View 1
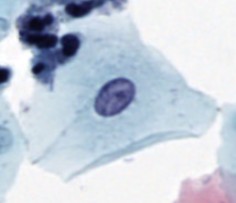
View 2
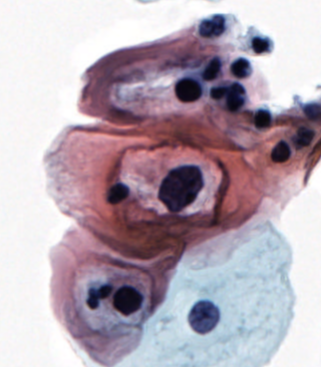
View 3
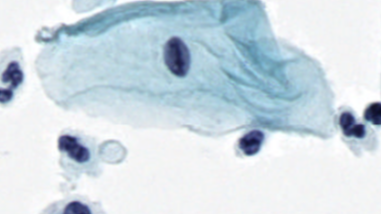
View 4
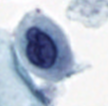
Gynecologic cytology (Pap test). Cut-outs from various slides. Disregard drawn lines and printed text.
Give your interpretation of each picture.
View 1: intermediate squamous cell(s)
View 2: LSIL
View 3: intermediate squamous cell(s)
View 4: HSIL